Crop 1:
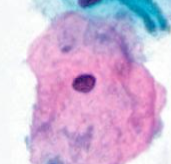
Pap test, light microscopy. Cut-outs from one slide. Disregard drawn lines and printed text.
Finding: superficial squamous cell(s)
Category: normal cellular component
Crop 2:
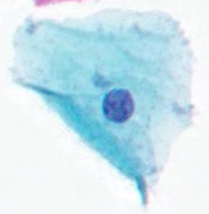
Finding: intermediate squamous cell(s)
Category: normal cellular component
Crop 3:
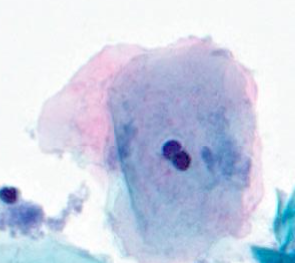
Finding: superficial squamous cell(s)
Category: normal cellular component